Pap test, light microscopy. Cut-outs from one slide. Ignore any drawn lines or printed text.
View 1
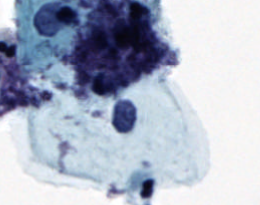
This shows intermediate squamous cell(s).
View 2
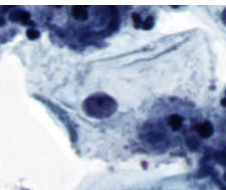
This shows intermediate squamous cell(s).
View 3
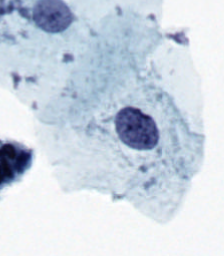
The finding here is intermediate squamous cell(s).